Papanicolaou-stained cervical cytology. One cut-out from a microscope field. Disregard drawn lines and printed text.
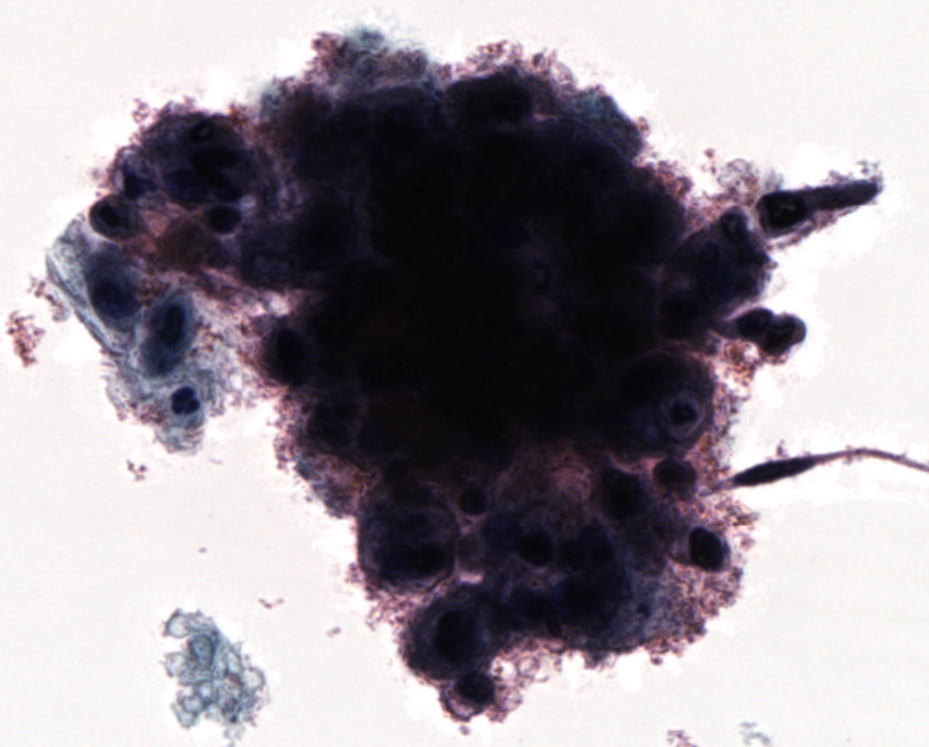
Squamous cell carcinoma (SCC). Category: epithelial cell abnormality, squamous.